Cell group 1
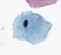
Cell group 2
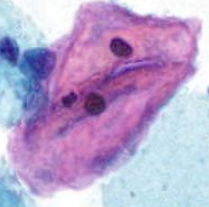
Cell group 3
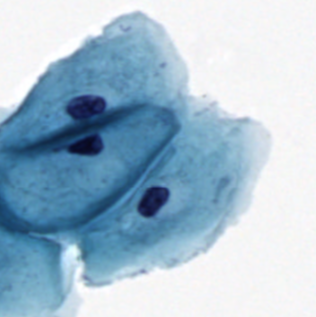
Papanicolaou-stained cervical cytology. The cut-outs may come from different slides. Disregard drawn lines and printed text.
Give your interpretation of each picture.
Cell group 1: intermediate squamous cell(s)
Cell group 2: superficial squamous cell(s)
Cell group 3: superficial squamous cell(s)